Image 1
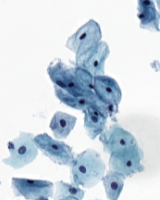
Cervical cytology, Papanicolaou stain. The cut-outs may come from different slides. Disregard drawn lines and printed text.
Intermediate squamous cell(s). Category: normal cellular component.
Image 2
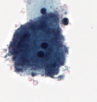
Seen here: shift in flora suggestive of bacterial vaginosis (category: organism).
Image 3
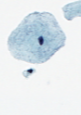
The finding here is superficial squamous cell(s).